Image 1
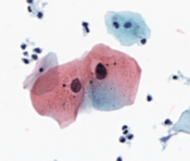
Papanicolaou-stained cervical cytology.
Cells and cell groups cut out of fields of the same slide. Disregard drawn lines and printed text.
The finding here is LSIL.
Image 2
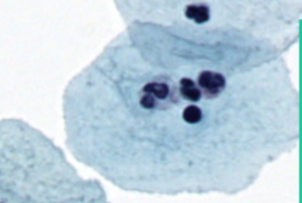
Interpretation: intermediate squamous cell(s).
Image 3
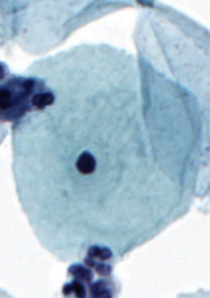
Read as superficial squamous cell(s).
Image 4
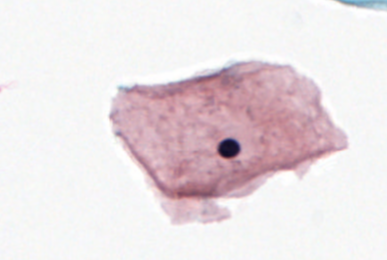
Interpretation: superficial squamous cell(s).
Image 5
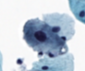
Atypical squamous cells of undetermined significance (ASC-US). Category: epithelial cell abnormality, squamous.